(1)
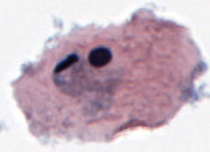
Cervical Pap test under the microscope.
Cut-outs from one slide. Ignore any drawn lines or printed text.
Superficial squamous cell(s). Category: normal cellular component.
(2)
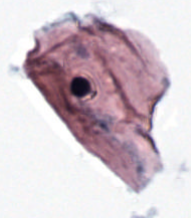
The finding here is superficial squamous cell(s).
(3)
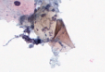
Seen here: keratotic change (category: non-neoplastic finding).
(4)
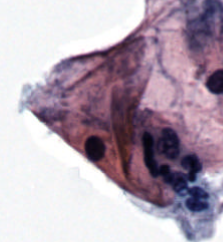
Seen here: superficial squamous cell(s) (category: normal cellular component).